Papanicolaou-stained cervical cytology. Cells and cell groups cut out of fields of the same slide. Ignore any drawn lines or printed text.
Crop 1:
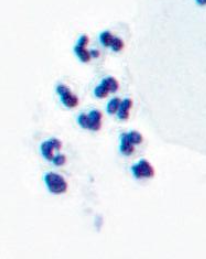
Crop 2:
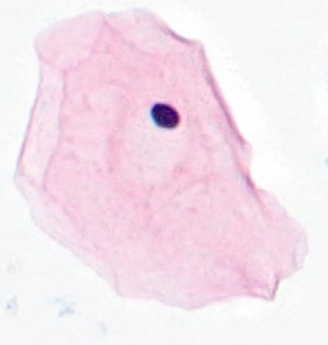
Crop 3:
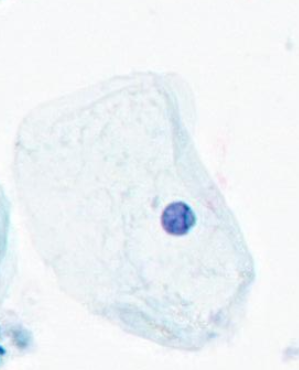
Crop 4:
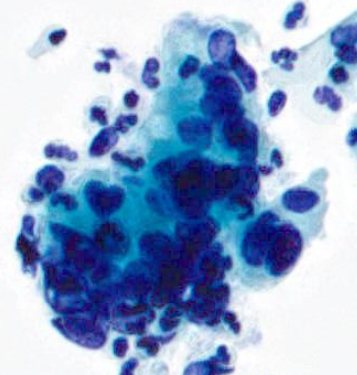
Crop 1: neutrophil(s)
Crop 2: superficial squamous cell(s)
Crop 3: intermediate squamous cell(s)
Crop 4: adenocarcinoma in situ